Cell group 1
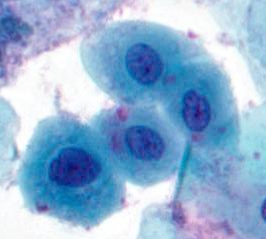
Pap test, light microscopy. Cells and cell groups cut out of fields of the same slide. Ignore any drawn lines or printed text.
Squamous metaplasia.
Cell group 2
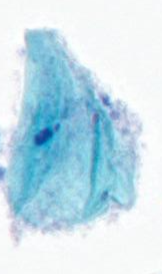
This shows Gardnerella vaginalis (shift in flora suggestive of bacterial vaginosis).
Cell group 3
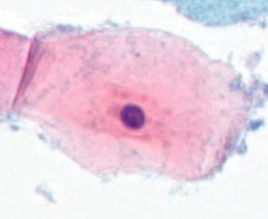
Read as superficial squamous cell(s).
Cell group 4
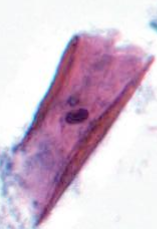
Superficial squamous cell(s). Category: normal cellular component.
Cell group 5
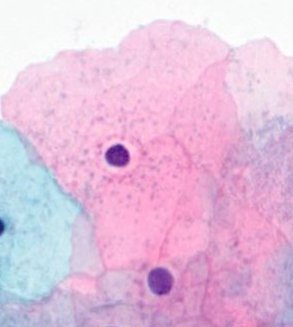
Read as superficial squamous cell(s).